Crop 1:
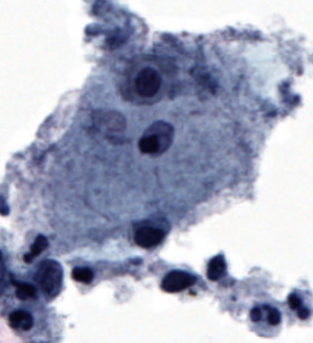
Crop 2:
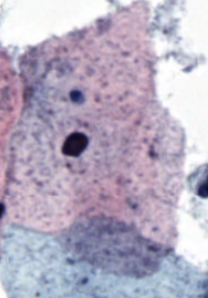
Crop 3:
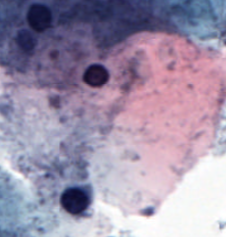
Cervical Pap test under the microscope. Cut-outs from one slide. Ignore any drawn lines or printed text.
Crop 1: intermediate squamous cell(s)
Crop 2: superficial squamous cell(s)
Crop 3: superficial squamous cell(s)